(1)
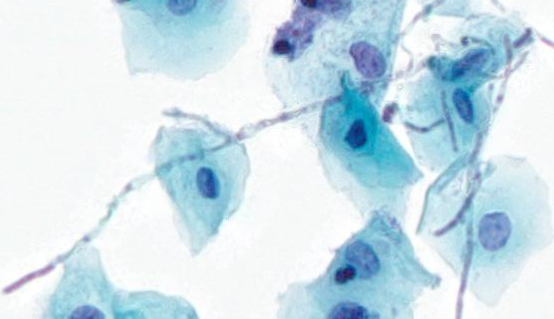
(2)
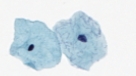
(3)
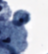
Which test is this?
Gynecologic cytology (Pap test).
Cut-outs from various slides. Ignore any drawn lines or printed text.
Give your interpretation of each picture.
Image 1: Candida spp.
Image 2: intermediate squamous cell(s)
Image 3: atypical squamous cells, cannot exclude HSIL (ASC-H)